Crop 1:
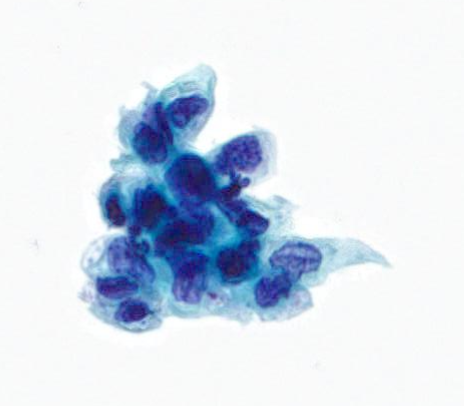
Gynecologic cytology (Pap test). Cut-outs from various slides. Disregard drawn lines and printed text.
{"finding": "LSIL", "category": "epithelial cell abnormality, squamous"}
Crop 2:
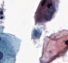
{"finding": "Trichomonas vaginalis", "category": "organism"}
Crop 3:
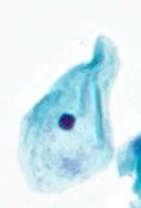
{"finding": "intermediate squamous cell(s)", "category": "normal cellular component"}
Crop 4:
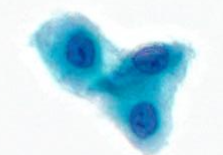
{"finding": "squamous metaplasia", "category": "non-neoplastic finding"}
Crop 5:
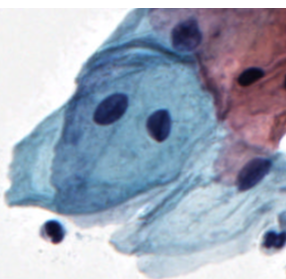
{"finding": "intermediate squamous cell(s)", "category": "normal cellular component"}